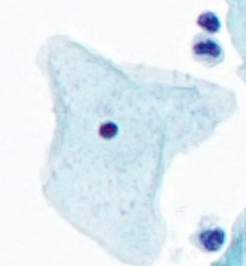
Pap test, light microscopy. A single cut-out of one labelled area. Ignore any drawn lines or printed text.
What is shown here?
Read as superficial squamous cell(s).